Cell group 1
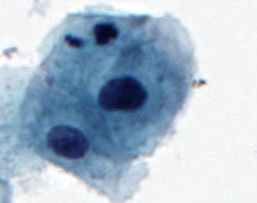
Cervical Pap test under the microscope.
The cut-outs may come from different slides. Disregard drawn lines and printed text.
Interpretation: squamous cell(s) with repair.
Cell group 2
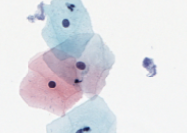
Superficial squamous cell(s). Category: normal cellular component.
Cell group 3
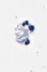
Read as polymorphonuclear neutrophil(s).
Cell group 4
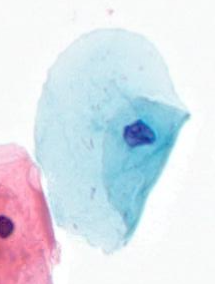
Intermediate squamous cell(s).
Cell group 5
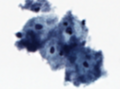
This shows shift in flora suggestive of bacterial vaginosis.
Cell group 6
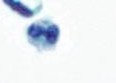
This shows polymorphonuclear neutrophil(s).
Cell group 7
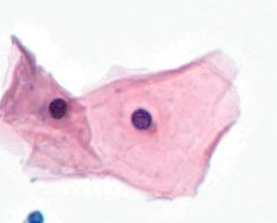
Read as superficial squamous cell(s).
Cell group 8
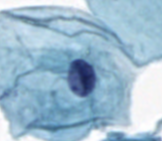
This shows intermediate squamous cell(s).